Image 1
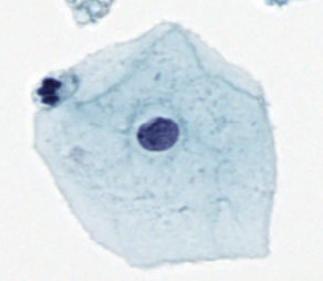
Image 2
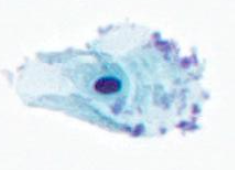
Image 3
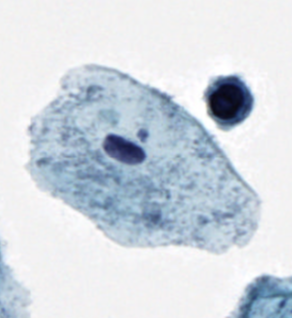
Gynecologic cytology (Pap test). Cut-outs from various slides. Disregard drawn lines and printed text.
{"image_1": "intermediate squamous cell(s)", "image_2": "superficial squamous cell(s)", "image_3": "intermediate squamous cell(s)"}